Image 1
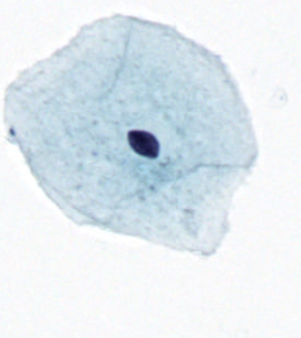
Pap test, light microscopy.
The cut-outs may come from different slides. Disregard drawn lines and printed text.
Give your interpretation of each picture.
Intermediate squamous cell(s). Category: normal cellular component.
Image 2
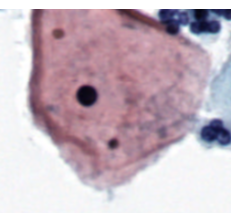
The finding here is superficial squamous cell(s).
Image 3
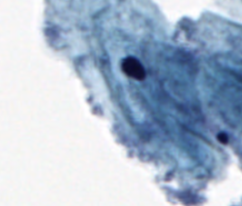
Superficial squamous cell(s). Category: normal cellular component.
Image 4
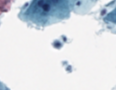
Interpretation: Trichomonas vaginalis.
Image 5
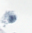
Read as Trichomonas vaginalis.